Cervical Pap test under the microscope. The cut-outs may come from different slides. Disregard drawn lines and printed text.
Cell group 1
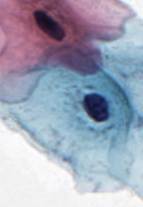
{"finding": "intermediate squamous cell(s)", "category": "normal cellular component"}
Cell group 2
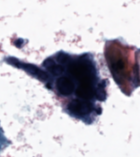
{"finding": "HSV-infected cell(s)", "category": "organism"}
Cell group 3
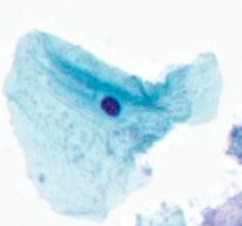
{"finding": "intermediate squamous cell(s)", "category": "normal cellular component"}
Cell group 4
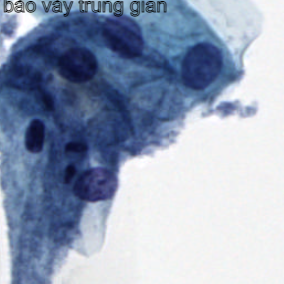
{"finding": "intermediate squamous cell(s)", "category": "normal cellular component"}
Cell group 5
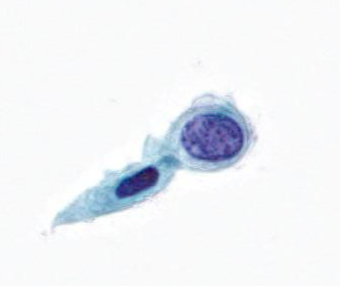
{"finding": "HSIL", "category": "epithelial cell abnormality, squamous"}